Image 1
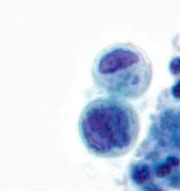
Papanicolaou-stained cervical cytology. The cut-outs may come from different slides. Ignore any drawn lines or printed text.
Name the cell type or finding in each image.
High-grade squamous intraepithelial lesion (HSIL).
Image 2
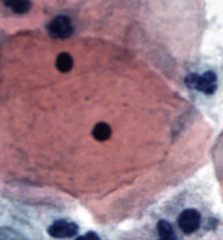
Read as superficial squamous cell(s).
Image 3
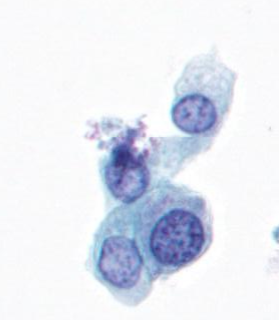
Atypical squamous cells, cannot exclude HSIL (ASC-H). Category: epithelial cell abnormality, squamous.
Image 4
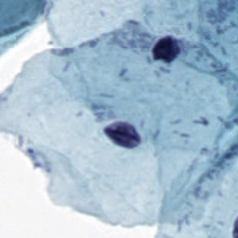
Superficial squamous cell(s). Category: normal cellular component.
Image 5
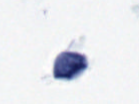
Interpretation: lymphocyte(s).